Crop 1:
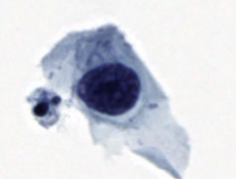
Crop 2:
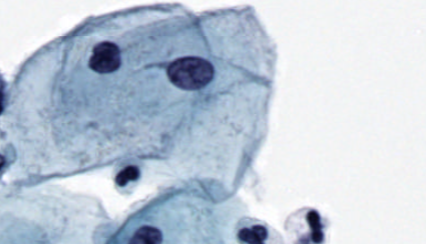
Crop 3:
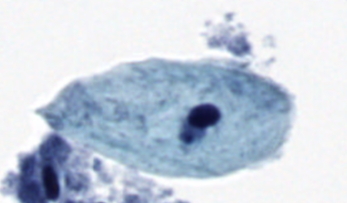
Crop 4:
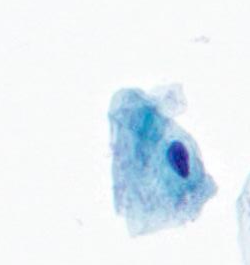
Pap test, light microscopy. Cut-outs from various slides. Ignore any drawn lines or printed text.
{"crop_1": "ASC-H", "crop_2": "intermediate squamous cell(s)", "crop_3": "superficial squamous cell(s)", "crop_4": "ASC-US"}